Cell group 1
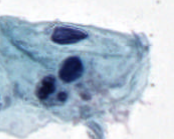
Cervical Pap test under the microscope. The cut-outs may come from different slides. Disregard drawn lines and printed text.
Finding: intermediate squamous cell(s)
Category: normal cellular component
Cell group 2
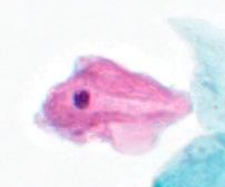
Finding: superficial squamous cell(s)
Category: normal cellular component
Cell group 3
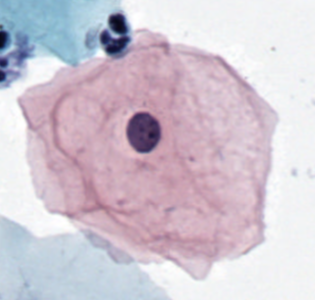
Finding: intermediate squamous cell(s)
Category: normal cellular component
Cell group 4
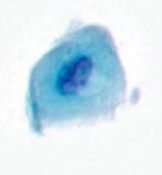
Finding: squamous metaplasia
Category: non-neoplastic finding
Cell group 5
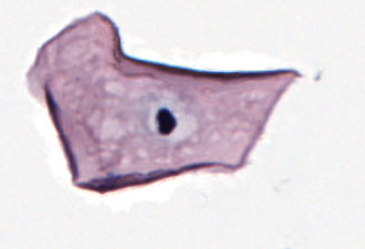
Finding: superficial squamous cell(s)
Category: normal cellular component
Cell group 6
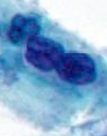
Finding: LSIL
Category: epithelial cell abnormality, squamous